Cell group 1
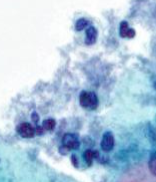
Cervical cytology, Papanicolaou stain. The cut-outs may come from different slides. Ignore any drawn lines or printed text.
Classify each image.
Interpretation: polymorphonuclear neutrophil(s).
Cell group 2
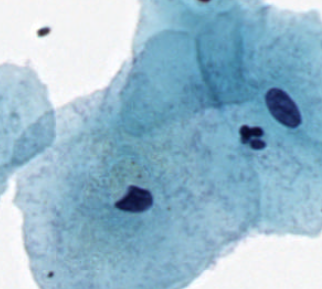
Intermediate squamous cell(s). Category: normal cellular component.
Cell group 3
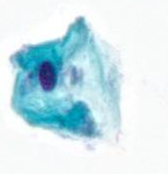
Intermediate squamous cell(s).
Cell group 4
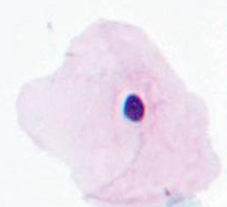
Read as superficial squamous cell(s).
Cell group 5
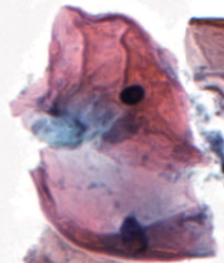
This shows superficial squamous cell(s).
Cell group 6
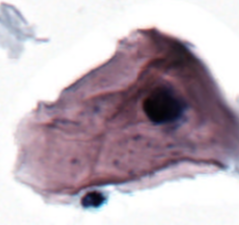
Seen here: superficial squamous cell(s) (category: normal cellular component).